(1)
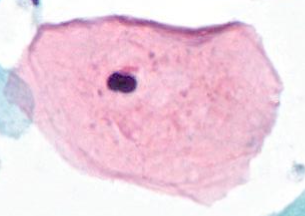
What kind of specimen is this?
Cervical Pap test under the microscope.
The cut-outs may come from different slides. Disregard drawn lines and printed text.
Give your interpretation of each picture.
Seen here: superficial squamous cell(s) (category: normal cellular component).
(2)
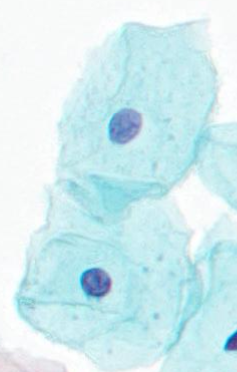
The finding here is intermediate squamous cell(s).
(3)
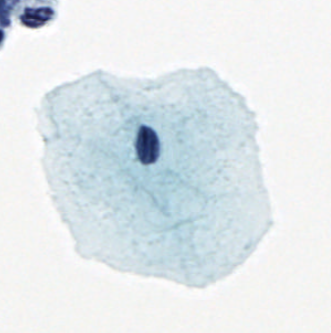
Read as intermediate squamous cell(s).